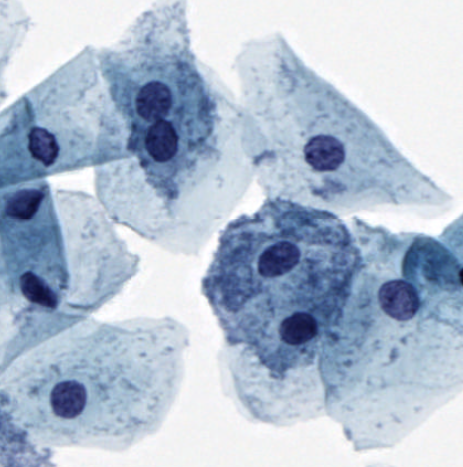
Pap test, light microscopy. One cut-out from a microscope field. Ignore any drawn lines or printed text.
Finding: intermediate squamous cell(s)
Category: normal cellular component